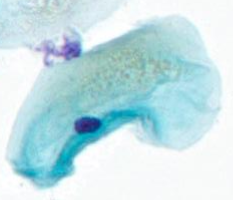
Cervical Pap test under the microscope.
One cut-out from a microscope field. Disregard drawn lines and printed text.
The finding here is superficial squamous cell(s).